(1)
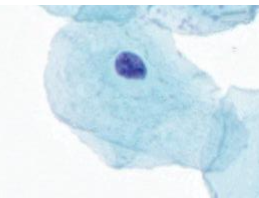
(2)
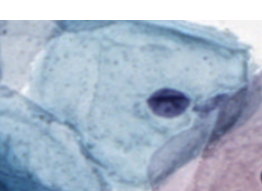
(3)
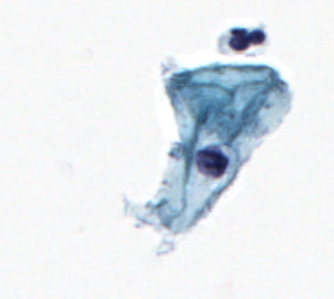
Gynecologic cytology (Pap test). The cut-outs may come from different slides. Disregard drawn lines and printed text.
Image 1: intermediate squamous cell(s)
Image 2: intermediate squamous cell(s)
Image 3: intermediate squamous cell(s)